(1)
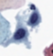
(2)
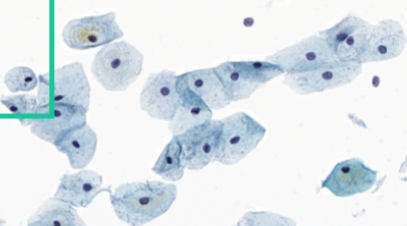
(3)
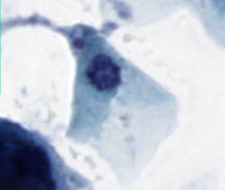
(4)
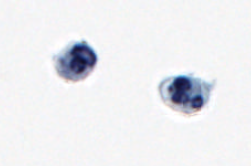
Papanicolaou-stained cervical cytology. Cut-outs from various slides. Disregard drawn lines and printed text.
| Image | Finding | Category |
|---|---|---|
| 1 | squamous metaplasia | non-neoplastic finding |
| 2 | intermediate squamous cell(s) | normal cellular component |
| 3 | intermediate squamous cell(s) | normal cellular component |
| 4 | polymorphonuclear neutrophil(s) | - |